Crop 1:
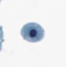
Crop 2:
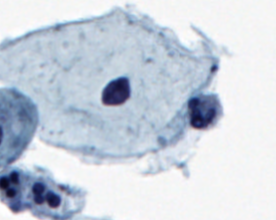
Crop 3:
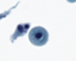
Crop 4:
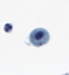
Pap test, light microscopy.
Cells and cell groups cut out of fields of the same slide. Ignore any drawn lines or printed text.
Crop 1: squamous metaplasia
Crop 2: intermediate squamous cell(s)
Crop 3: squamous metaplasia
Crop 4: squamous metaplasia